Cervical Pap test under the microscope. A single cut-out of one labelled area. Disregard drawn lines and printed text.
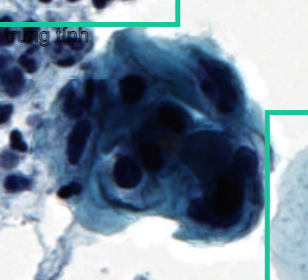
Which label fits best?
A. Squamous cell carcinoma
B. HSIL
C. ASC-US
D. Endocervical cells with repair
C. ASC-US